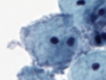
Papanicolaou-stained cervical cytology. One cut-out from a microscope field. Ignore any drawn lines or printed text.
{"finding": "Gardnerella vaginalis", "category": "organism"}